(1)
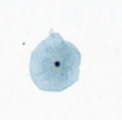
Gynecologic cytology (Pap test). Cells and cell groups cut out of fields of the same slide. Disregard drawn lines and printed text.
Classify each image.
The finding here is superficial squamous cell(s).
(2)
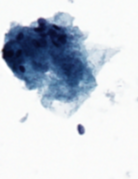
Interpretation: shift in flora suggestive of bacterial vaginosis.
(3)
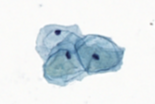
This shows superficial squamous cell(s).